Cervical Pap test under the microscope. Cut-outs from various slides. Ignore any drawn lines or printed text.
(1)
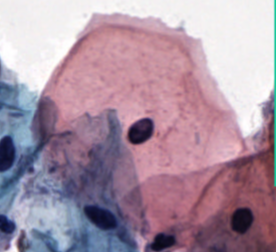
Superficial squamous cell(s).
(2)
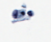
Polymorphonuclear neutrophil(s).
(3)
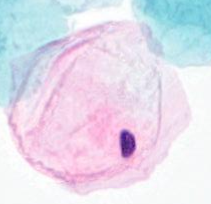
The finding here is superficial squamous cell(s).